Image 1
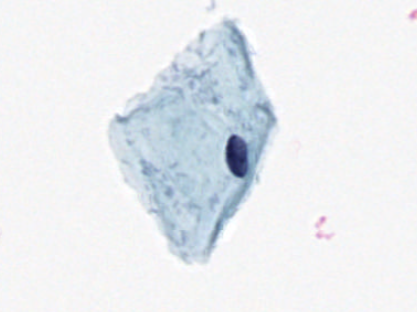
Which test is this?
Cervical cytology, Papanicolaou stain.
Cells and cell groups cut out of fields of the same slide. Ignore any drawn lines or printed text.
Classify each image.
The finding here is intermediate squamous cell(s).
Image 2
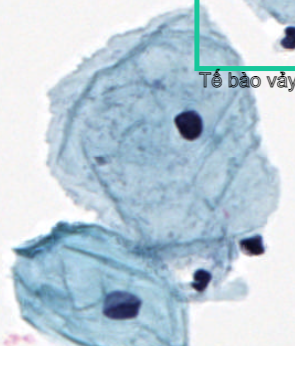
Intermediate squamous cell(s).
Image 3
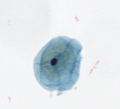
Read as pregnancy-associated change.
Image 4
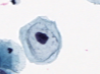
This shows atypical squamous cells of undetermined significance (ASC-US).
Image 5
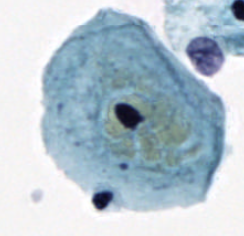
Pregnancy-associated change.
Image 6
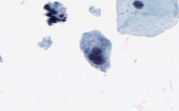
This shows atypical squamous cells of undetermined significance (ASC-US).
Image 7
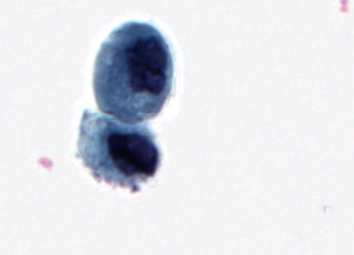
HSIL. Category: epithelial cell abnormality, squamous.
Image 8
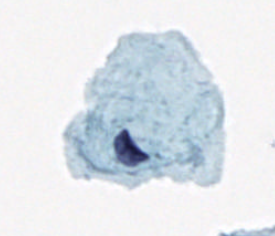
Intermediate squamous cell(s). Category: normal cellular component.